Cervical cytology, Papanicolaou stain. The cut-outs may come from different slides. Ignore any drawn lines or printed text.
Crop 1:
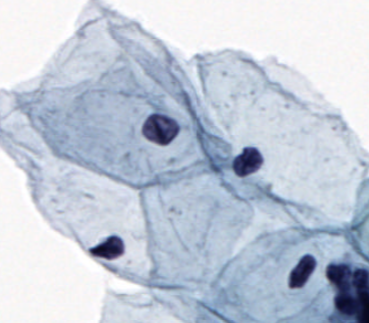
Finding: intermediate squamous cell(s)
Category: normal cellular component
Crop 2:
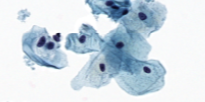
Finding: intermediate squamous cell(s)
Category: normal cellular component
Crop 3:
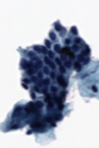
Finding: endocervical cell(s)
Category: normal cellular component
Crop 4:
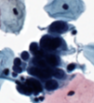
Finding: adenocarcinoma in situ
Category: epithelial cell abnormality, glandular
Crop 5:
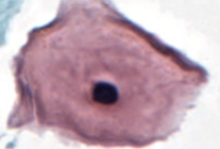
Finding: superficial squamous cell(s)
Category: normal cellular component
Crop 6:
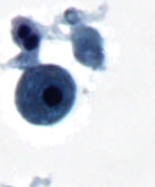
Finding: parabasal cell(s)
Category: normal cellular component